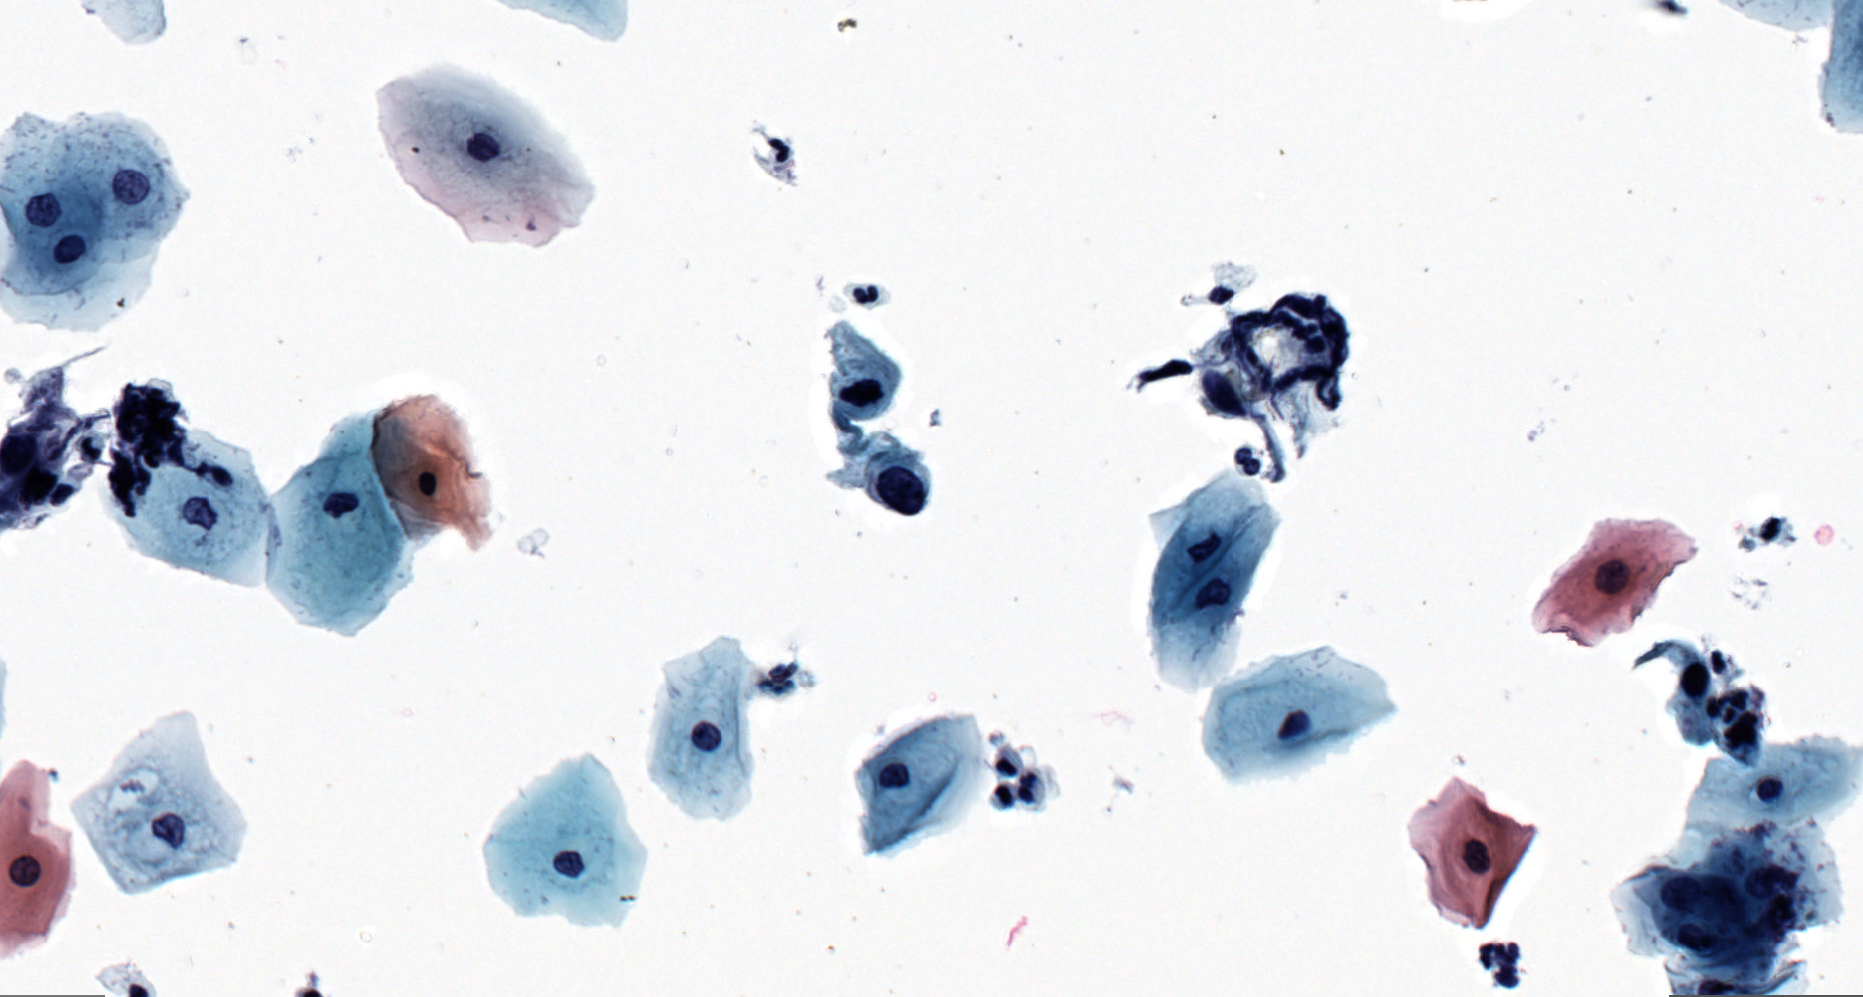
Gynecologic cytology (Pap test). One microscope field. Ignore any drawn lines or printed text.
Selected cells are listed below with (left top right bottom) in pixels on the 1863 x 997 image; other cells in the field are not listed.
1. Superficial squamous cell(s): (353 375 518 556)
2. Superficial squamous cell(s): (437 746 677 950)
3. High-grade squamous intraepithelial lesion (HSIL): (778 301 956 545)
4. High-grade squamous intraepithelial lesion (HSIL): (818 424 976 540)
5. Superficial squamous cell(s): (1395 754 1569 961)